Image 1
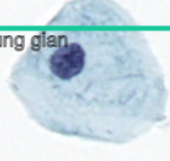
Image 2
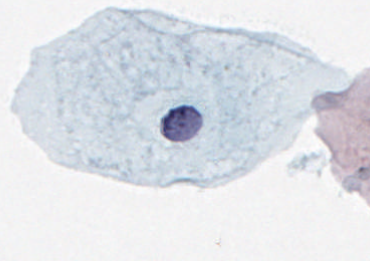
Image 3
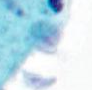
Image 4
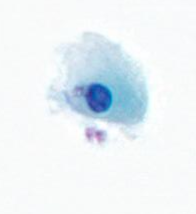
Cervical cytology, Papanicolaou stain.
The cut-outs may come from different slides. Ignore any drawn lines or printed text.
Image 1: intermediate squamous cell(s)
Image 2: intermediate squamous cell(s)
Image 3: Trichomonas vaginalis
Image 4: squamous metaplasia